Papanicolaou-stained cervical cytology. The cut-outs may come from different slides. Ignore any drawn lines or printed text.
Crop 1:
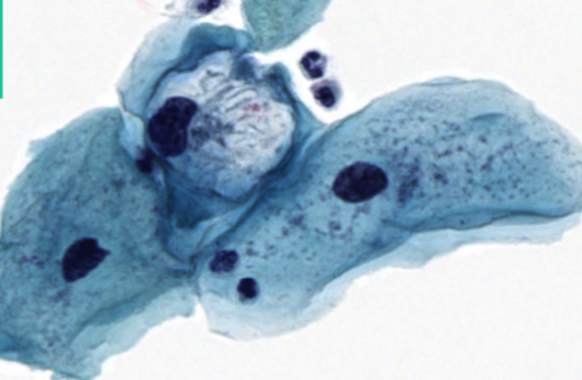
{"finding": "LSIL", "category": "epithelial cell abnormality, squamous"}
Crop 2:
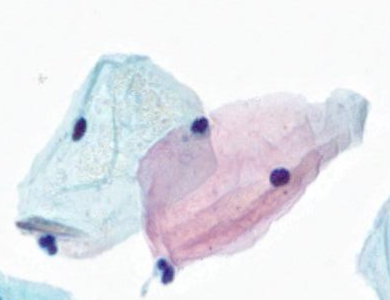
{"finding": "superficial squamous cell(s)", "category": "normal cellular component"}
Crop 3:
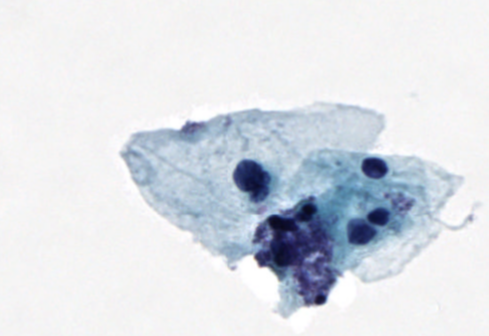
{"finding": "intermediate squamous cell(s)", "category": "normal cellular component"}
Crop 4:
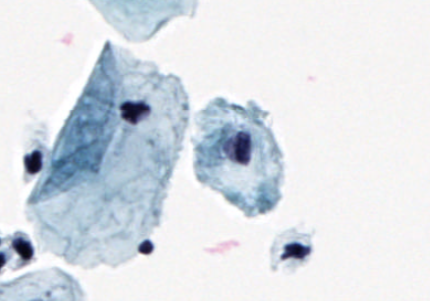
{"finding": "superficial squamous cell(s)", "category": "normal cellular component"}